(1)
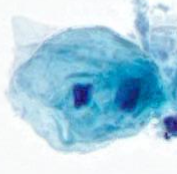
Pap test, light microscopy.
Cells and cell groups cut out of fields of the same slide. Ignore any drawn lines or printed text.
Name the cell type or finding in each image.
This shows intermediate squamous cell(s).
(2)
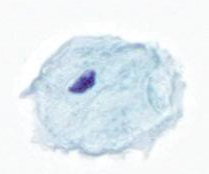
Read as intermediate squamous cell(s).
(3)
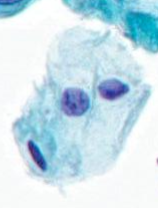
Atypical squamous cells of undetermined significance (ASC-US).
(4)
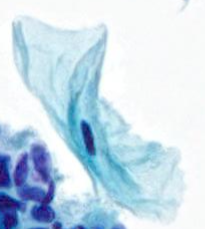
This shows atypical squamous cells of undetermined significance (ASC-US).
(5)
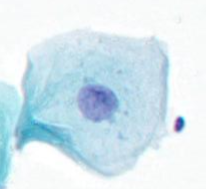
The finding here is intermediate squamous cell(s).
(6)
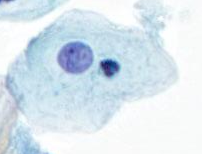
Atypical squamous cells of undetermined significance (ASC-US). Category: epithelial cell abnormality, squamous.